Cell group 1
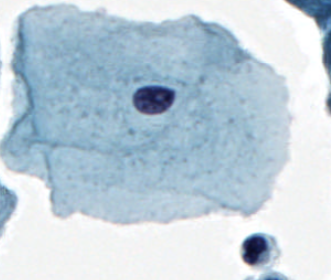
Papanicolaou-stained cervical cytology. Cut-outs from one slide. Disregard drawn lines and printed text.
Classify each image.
Intermediate squamous cell(s). Category: normal cellular component.
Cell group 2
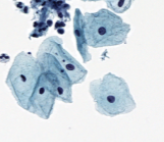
Seen here: intermediate squamous cell(s) (category: normal cellular component).
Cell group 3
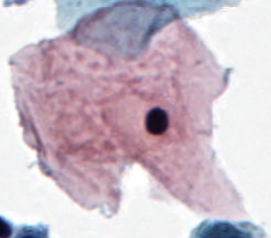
This shows superficial squamous cell(s).
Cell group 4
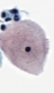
Seen here: superficial squamous cell(s) (category: normal cellular component).
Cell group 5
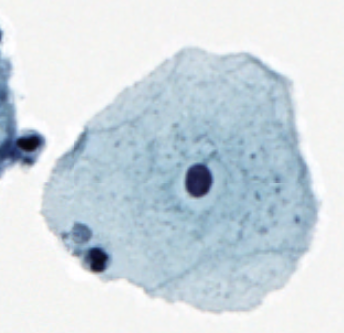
This shows intermediate squamous cell(s).
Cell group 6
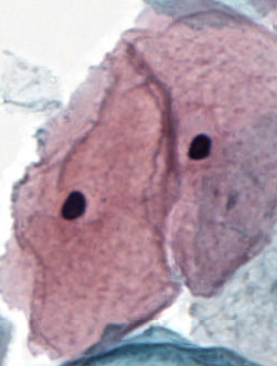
Interpretation: superficial squamous cell(s).
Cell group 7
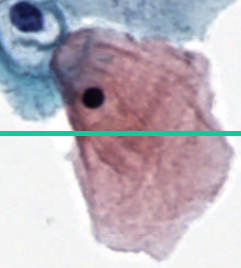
Superficial squamous cell(s).
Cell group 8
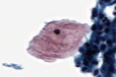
Superficial squamous cell(s).